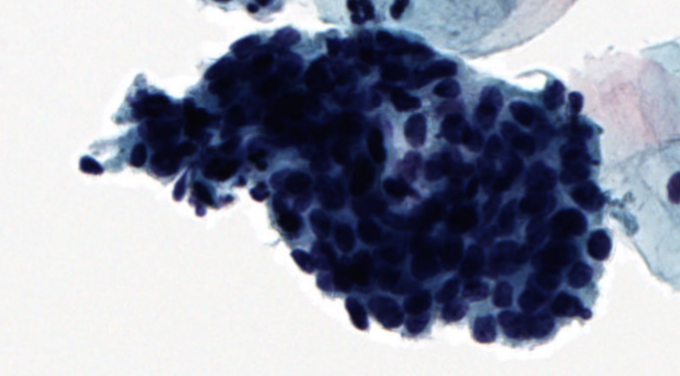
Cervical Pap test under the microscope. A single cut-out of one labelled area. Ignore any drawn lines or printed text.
{"finding": "endocervical cell(s)", "category": "normal cellular component"}